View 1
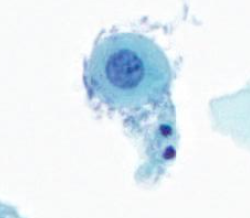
Pap test, light microscopy.
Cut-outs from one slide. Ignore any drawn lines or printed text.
Interpretation: squamous metaplasia.
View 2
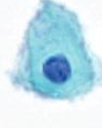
This shows squamous metaplasia.
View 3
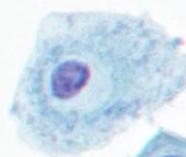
Superficial squamous cell(s).
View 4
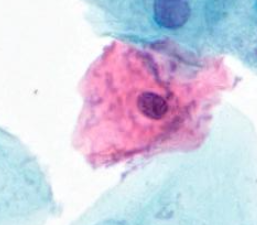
The finding here is ASC-US.